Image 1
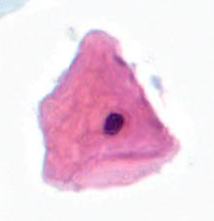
Cervical cytology, Papanicolaou stain.
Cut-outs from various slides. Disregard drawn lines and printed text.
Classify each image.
Interpretation: superficial squamous cell(s).
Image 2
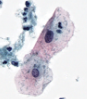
The finding here is intermediate squamous cell(s).
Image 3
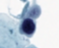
Atypical squamous cells, cannot exclude HSIL (ASC-H). Category: epithelial cell abnormality, squamous.
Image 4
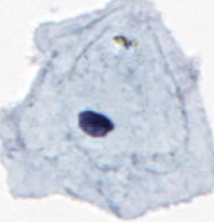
Seen here: intermediate squamous cell(s) (category: normal cellular component).
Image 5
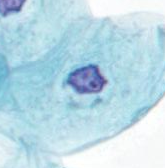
Read as intermediate squamous cell(s).